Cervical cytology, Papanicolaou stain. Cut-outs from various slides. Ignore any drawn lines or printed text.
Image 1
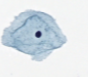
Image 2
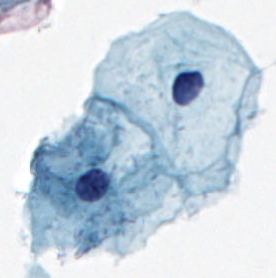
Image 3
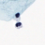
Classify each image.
Image 1: intermediate squamous cell(s)
Image 2: intermediate squamous cell(s)
Image 3: neutrophil(s)